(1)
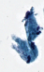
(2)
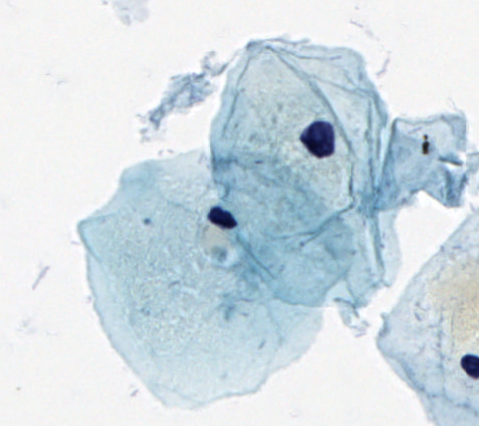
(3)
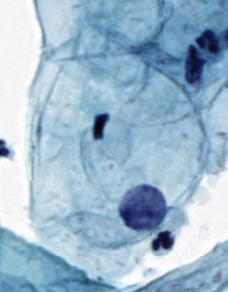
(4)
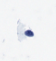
Gynecologic cytology (Pap test).
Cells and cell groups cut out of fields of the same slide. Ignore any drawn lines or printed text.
Image 1: squamous metaplasia
Image 2: intermediate squamous cell(s)
Image 3: intermediate squamous cell(s)
Image 4: lymphocyte(s)